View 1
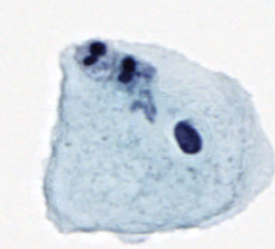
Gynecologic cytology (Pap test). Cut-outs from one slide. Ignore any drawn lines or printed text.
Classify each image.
Superficial squamous cell(s).
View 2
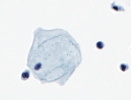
Interpretation: superficial squamous cell(s).
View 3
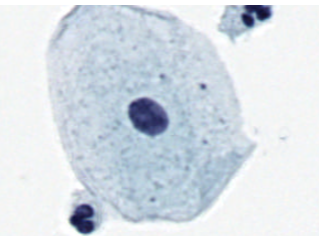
Read as intermediate squamous cell(s).
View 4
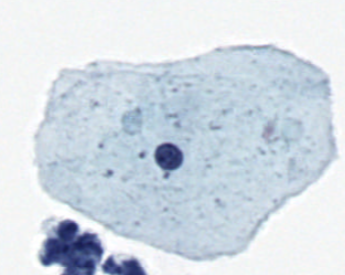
The finding here is superficial squamous cell(s).
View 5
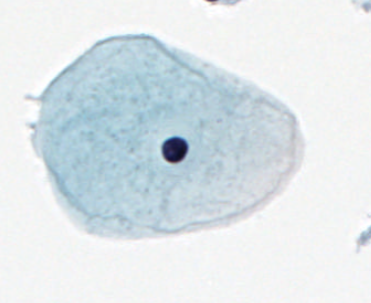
Interpretation: superficial squamous cell(s).
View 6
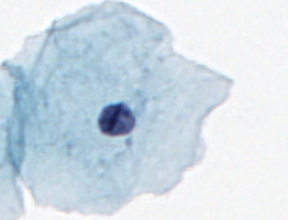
Read as intermediate squamous cell(s).
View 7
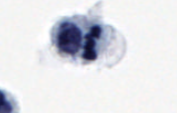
Neutrophil(s).
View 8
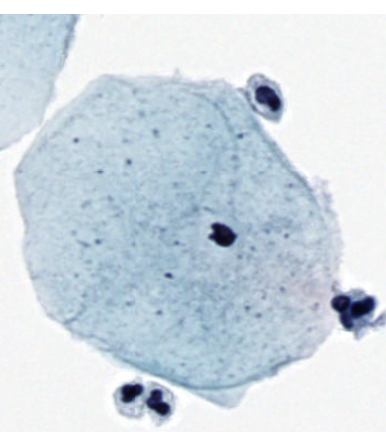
Interpretation: superficial squamous cell(s).